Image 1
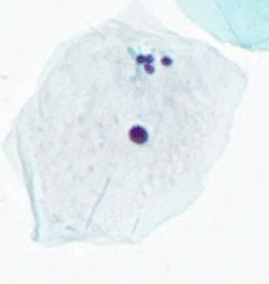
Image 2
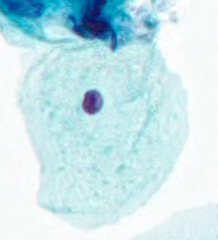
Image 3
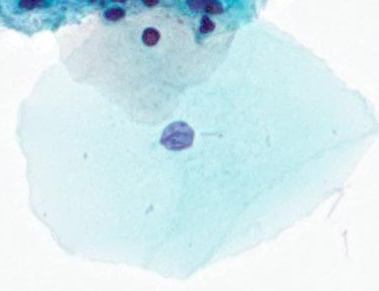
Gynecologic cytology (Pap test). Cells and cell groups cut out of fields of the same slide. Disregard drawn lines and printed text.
Image 1: superficial squamous cell(s)
Image 2: superficial squamous cell(s)
Image 3: intermediate squamous cell(s)